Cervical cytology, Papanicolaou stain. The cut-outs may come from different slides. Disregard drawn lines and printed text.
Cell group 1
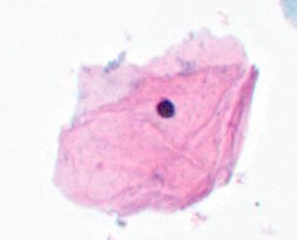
Interpretation: superficial squamous cell(s).
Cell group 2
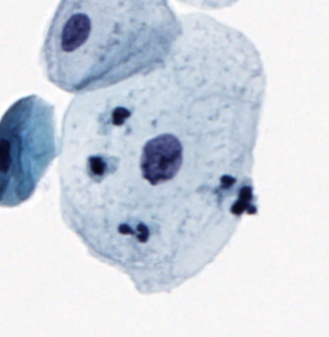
Interpretation: intermediate squamous cell(s).
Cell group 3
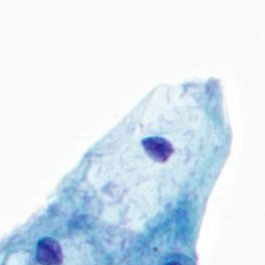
Seen here: atypical squamous cells of undetermined significance (ASC-US) (category: epithelial cell abnormality, squamous).
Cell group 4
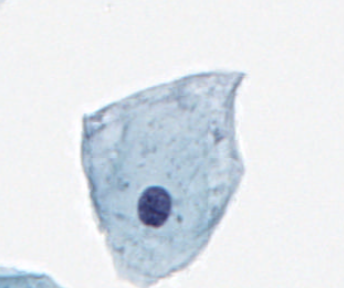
Intermediate squamous cell(s). Category: normal cellular component.
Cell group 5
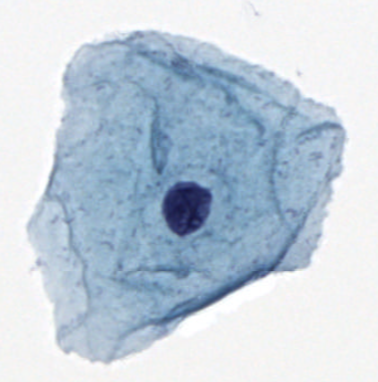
Intermediate squamous cell(s). Category: normal cellular component.